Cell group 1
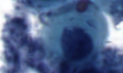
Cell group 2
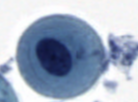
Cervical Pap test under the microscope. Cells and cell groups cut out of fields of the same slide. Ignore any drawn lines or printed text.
Cell group 1: parabasal cell(s)
Cell group 2: parabasal cell(s)